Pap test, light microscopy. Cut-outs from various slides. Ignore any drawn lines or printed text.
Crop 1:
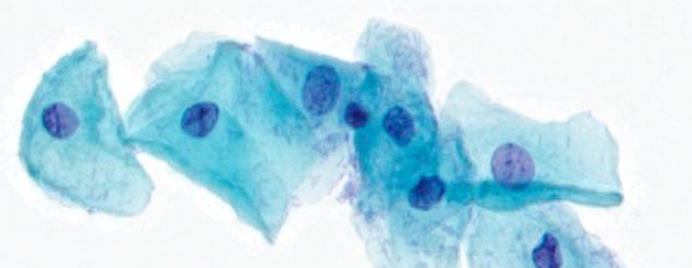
Interpretation: intermediate squamous cell(s).
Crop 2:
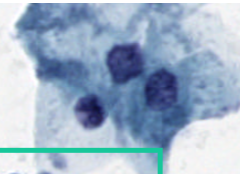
Interpretation: intermediate squamous cell(s).
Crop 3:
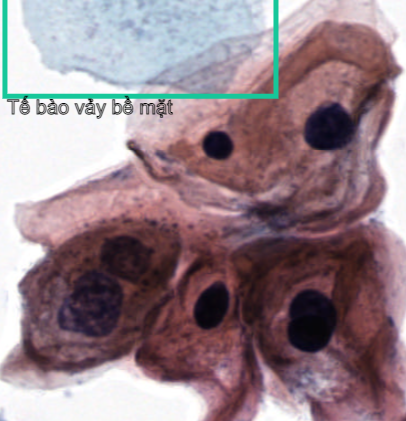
Low-grade squamous intraepithelial lesion (LSIL).